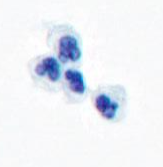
Gynecologic cytology (Pap test).
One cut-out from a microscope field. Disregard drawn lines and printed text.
Finding: neutrophil(s)